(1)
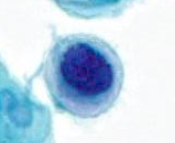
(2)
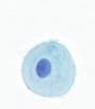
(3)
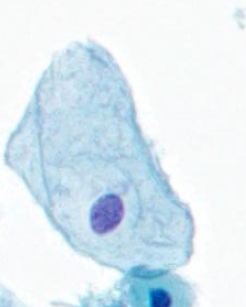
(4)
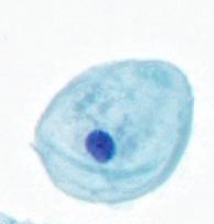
Gynecologic cytology (Pap test).
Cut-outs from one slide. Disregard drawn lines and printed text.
{"image_1": "ASC-H", "image_2": "intermediate squamous cell(s)", "image_3": "intermediate squamous cell(s)", "image_4": "intermediate squamous cell(s)"}